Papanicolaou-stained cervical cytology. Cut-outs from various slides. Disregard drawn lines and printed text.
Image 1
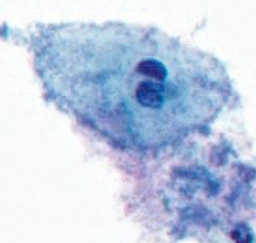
{"finding": "Gardnerella vaginalis", "category": "organism"}
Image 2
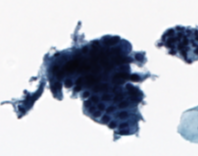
{"finding": "endocervical cell(s)", "category": "normal cellular component"}
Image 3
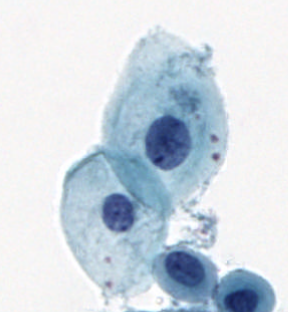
{"finding": "parabasal cell(s)", "category": "normal cellular component"}
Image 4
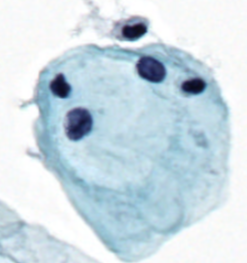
{"finding": "intermediate squamous cell(s)", "category": "normal cellular component"}
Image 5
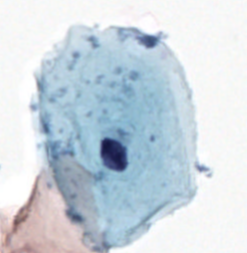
{"finding": "superficial squamous cell(s)", "category": "normal cellular component"}